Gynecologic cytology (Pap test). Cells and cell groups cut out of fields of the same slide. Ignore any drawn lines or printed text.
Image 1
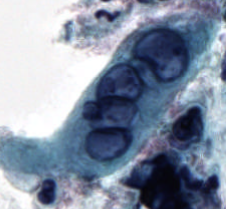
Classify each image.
The finding here is HSV-infected cell(s).
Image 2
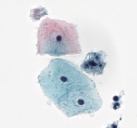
The finding here is superficial squamous cell(s).
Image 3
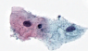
Intermediate squamous cell(s). Category: normal cellular component.
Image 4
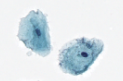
This shows superficial squamous cell(s).
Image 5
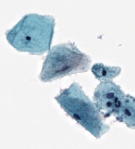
Interpretation: superficial squamous cell(s).